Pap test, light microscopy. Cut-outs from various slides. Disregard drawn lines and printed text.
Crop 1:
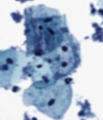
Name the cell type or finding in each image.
This shows Gardnerella vaginalis (shift in flora suggestive of bacterial vaginosis).
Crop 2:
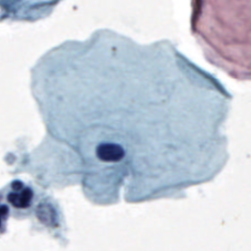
Seen here: superficial squamous cell(s) (category: normal cellular component).